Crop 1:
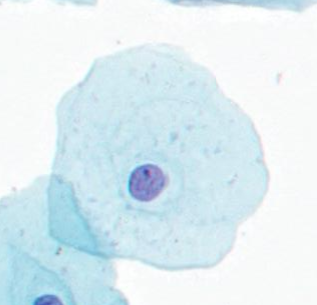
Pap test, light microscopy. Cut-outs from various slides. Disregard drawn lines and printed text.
{"finding": "intermediate squamous cell(s)", "category": "normal cellular component"}
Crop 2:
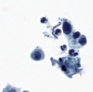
{"finding": "ASC-H", "category": "epithelial cell abnormality, squamous"}
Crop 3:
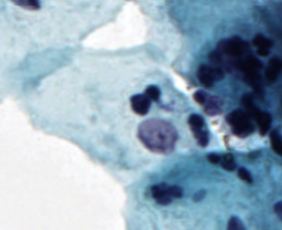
{"finding": "intermediate squamous cell(s)", "category": "normal cellular component"}
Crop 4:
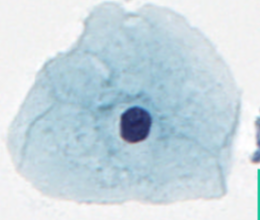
{"finding": "intermediate squamous cell(s)", "category": "normal cellular component"}
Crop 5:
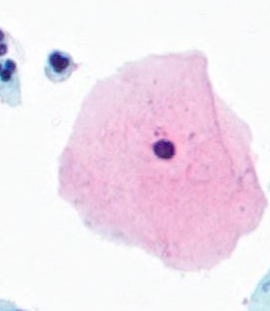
{"finding": "superficial squamous cell(s)", "category": "normal cellular component"}
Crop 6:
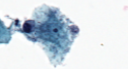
{"finding": "Gardnerella vaginalis", "category": "organism"}